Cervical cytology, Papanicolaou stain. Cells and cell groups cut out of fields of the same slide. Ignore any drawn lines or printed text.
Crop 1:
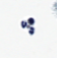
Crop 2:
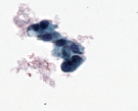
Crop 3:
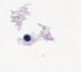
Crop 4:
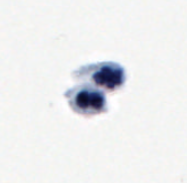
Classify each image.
Crop 1: polymorphonuclear neutrophil(s)
Crop 2: ASC-H
Crop 3: lymphocyte(s)
Crop 4: polymorphonuclear neutrophil(s)